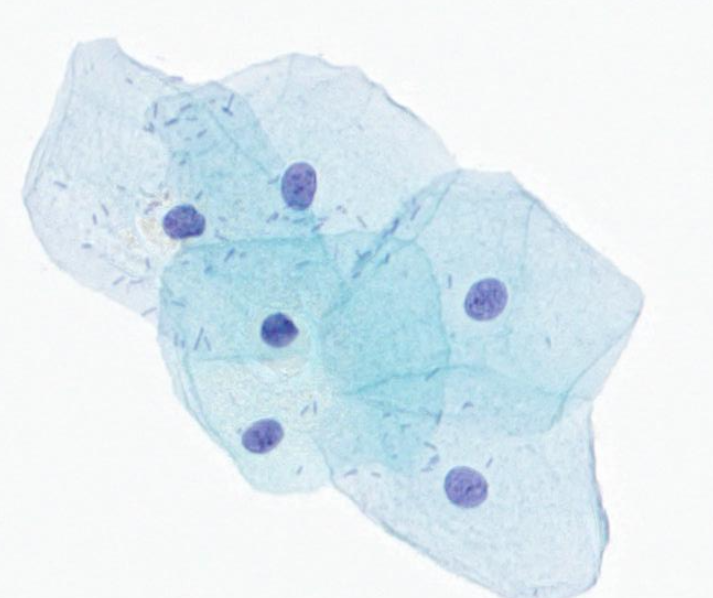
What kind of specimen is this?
Pap test, light microscopy.
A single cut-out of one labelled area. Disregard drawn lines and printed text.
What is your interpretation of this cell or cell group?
Seen here: intermediate squamous cell(s) (category: normal cellular component).